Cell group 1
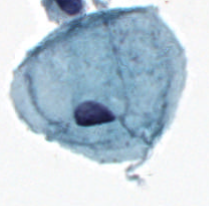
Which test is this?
Cervical cytology, Papanicolaou stain.
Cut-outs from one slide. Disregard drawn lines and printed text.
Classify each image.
Read as intermediate squamous cell(s).
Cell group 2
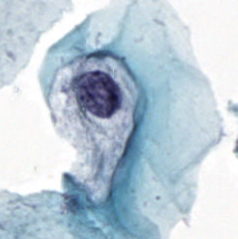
Low-grade squamous intraepithelial lesion (LSIL). Category: epithelial cell abnormality, squamous.
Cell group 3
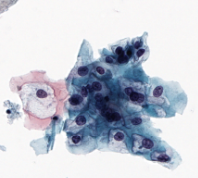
The finding here is low-grade squamous intraepithelial lesion (LSIL).
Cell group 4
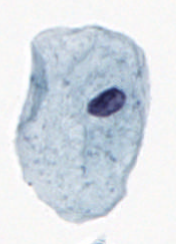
Intermediate squamous cell(s). Category: normal cellular component.